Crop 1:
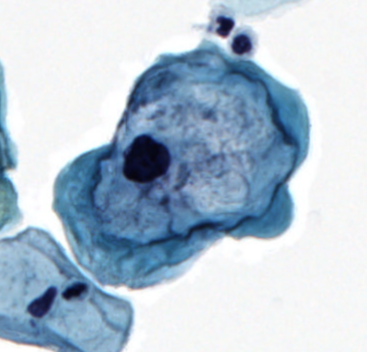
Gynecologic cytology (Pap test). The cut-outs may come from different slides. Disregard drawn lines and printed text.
{"finding": "LSIL", "category": "epithelial cell abnormality, squamous"}
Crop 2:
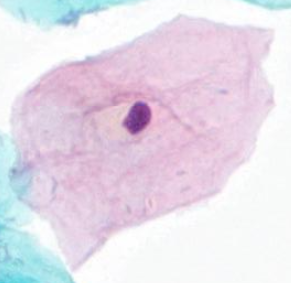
{"finding": "superficial squamous cell(s)", "category": "normal cellular component"}
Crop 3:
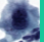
{"finding": "LSIL", "category": "epithelial cell abnormality, squamous"}
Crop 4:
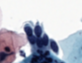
{"finding": "atypical glandular cells, favor neoplastic", "category": "epithelial cell abnormality, glandular"}
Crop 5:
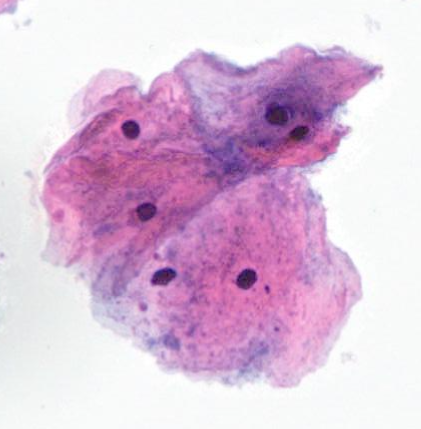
{"finding": "superficial squamous cell(s)", "category": "normal cellular component"}
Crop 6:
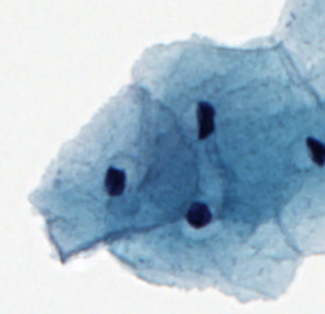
{"finding": "superficial squamous cell(s)", "category": "normal cellular component"}
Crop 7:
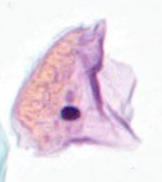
{"finding": "superficial squamous cell(s)", "category": "normal cellular component"}
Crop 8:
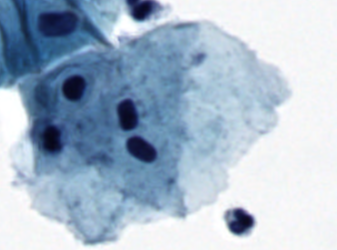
{"finding": "superficial squamous cell(s)", "category": "normal cellular component"}